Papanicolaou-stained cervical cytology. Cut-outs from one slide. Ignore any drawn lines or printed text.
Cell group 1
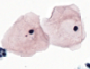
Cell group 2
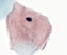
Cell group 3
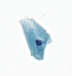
Cell group 1: superficial squamous cell(s)
Cell group 2: superficial squamous cell(s)
Cell group 3: intermediate squamous cell(s)